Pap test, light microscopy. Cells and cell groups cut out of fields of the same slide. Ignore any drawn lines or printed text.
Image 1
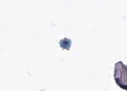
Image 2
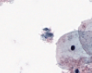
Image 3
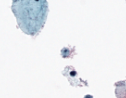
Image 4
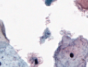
{"image_1": "Trichomonas vaginalis", "image_2": "Trichomonas vaginalis", "image_3": "Trichomonas vaginalis", "image_4": "Trichomonas vaginalis"}